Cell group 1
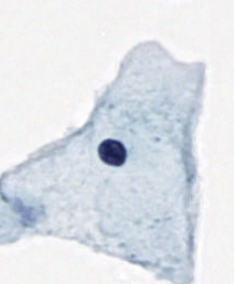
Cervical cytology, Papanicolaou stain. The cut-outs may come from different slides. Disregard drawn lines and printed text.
Seen here: superficial squamous cell(s) (category: normal cellular component).
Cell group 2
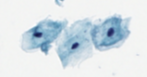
Superficial squamous cell(s).
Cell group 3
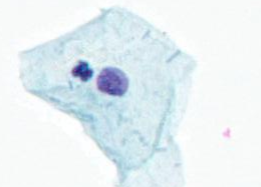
The finding here is intermediate squamous cell(s).
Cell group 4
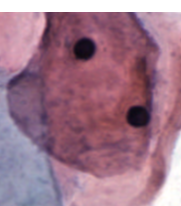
Seen here: superficial squamous cell(s) (category: normal cellular component).
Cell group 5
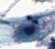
Squamous metaplasia. Category: non-neoplastic finding.